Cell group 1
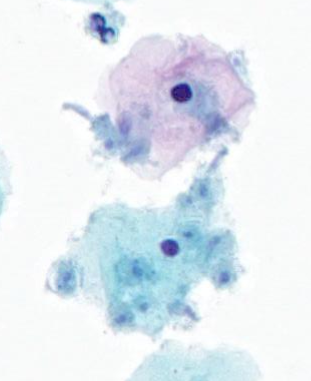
Papanicolaou-stained cervical cytology.
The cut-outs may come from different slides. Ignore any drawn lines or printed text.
Trichomonas vaginalis. Category: organism.
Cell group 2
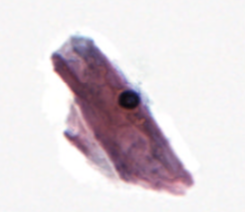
The finding here is superficial squamous cell(s).
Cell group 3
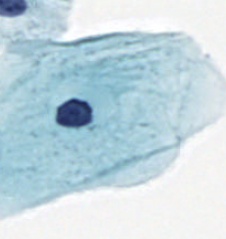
Seen here: intermediate squamous cell(s) (category: normal cellular component).
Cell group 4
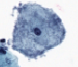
The finding here is shift in flora suggestive of bacterial vaginosis.
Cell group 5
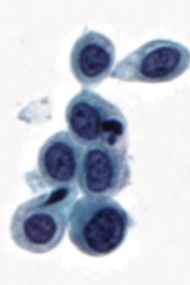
Interpretation: ASC-H.